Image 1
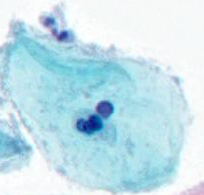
Cervical cytology, Papanicolaou stain.
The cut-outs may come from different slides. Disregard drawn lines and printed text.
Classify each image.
The finding here is superficial squamous cell(s).
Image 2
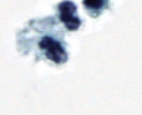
Interpretation: polymorphonuclear neutrophil(s).
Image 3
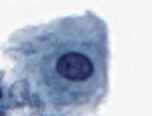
Intermediate squamous cell(s). Category: normal cellular component.
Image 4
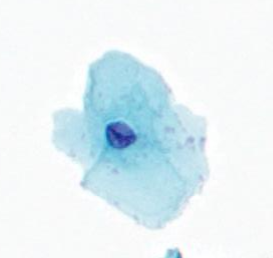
Intermediate squamous cell(s). Category: normal cellular component.
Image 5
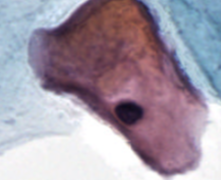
This shows superficial squamous cell(s).